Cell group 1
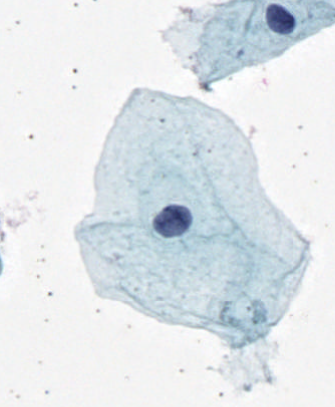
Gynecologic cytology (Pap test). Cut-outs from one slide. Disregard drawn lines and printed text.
Intermediate squamous cell(s). Category: normal cellular component.
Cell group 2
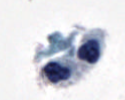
Interpretation: neutrophil(s).
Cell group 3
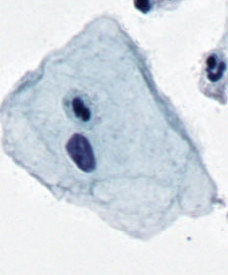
Seen here: intermediate squamous cell(s) (category: normal cellular component).
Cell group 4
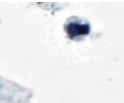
This shows neutrophil(s).
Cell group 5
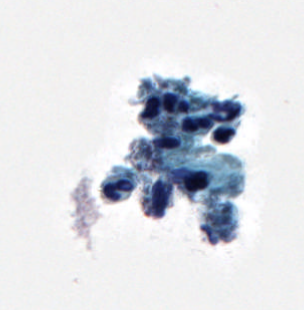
Neutrophil(s).
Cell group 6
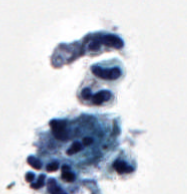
Read as neutrophil(s).
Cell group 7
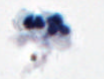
This shows neutrophil(s).
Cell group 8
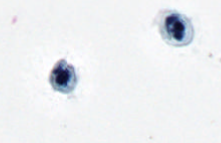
Read as neutrophil(s).